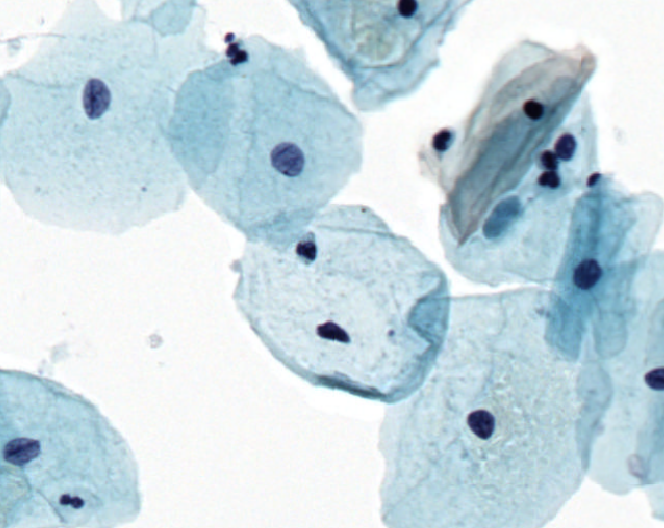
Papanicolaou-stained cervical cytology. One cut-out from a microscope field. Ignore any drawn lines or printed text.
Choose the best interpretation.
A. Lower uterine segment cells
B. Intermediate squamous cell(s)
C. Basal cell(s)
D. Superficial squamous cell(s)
B. Intermediate squamous cell(s)